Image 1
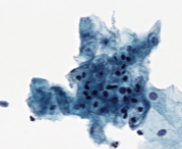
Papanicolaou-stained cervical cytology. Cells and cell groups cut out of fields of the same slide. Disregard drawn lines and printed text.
Interpretation: intermediate squamous cell(s).
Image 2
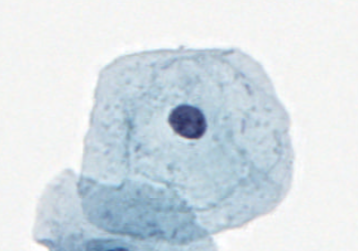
This shows intermediate squamous cell(s).
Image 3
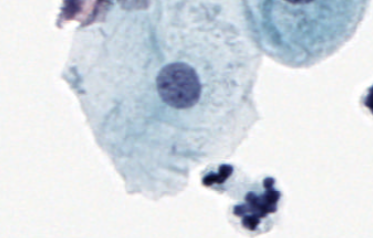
Interpretation: intermediate squamous cell(s).